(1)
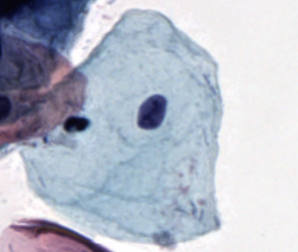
Cervical Pap test under the microscope.
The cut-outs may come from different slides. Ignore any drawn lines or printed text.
Finding: intermediate squamous cell(s)
Category: normal cellular component
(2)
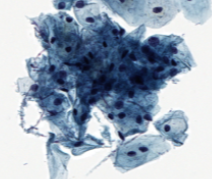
Finding: fungal organisms morphologically consistent with Candida spp.
Category: organism
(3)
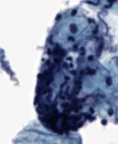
Finding: Gardnerella vaginalis (shift in flora suggestive of bacterial vaginosis)
Category: organism
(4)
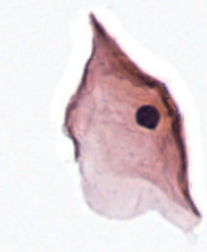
Finding: superficial squamous cell(s)
Category: normal cellular component